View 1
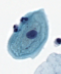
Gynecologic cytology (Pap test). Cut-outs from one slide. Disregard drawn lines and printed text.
Interpretation: parabasal cell(s).
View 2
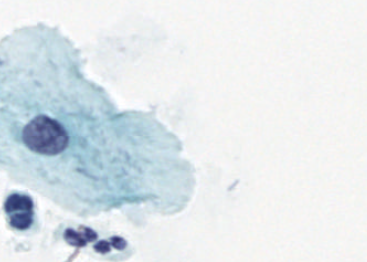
Interpretation: intermediate squamous cell(s).